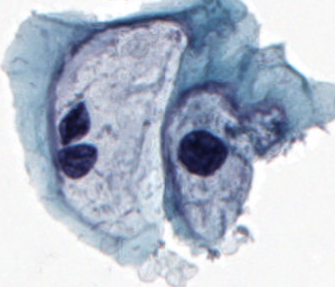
Cervical cytology, Papanicolaou stain.
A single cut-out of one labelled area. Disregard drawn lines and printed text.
Finding: LSIL
Category: epithelial cell abnormality, squamous